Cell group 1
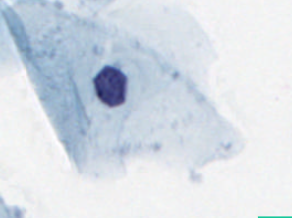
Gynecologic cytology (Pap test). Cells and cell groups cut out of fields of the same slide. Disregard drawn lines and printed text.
The finding here is superficial squamous cell(s).
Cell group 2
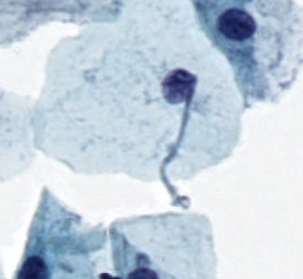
Seen here: Candida spp. (category: organism).
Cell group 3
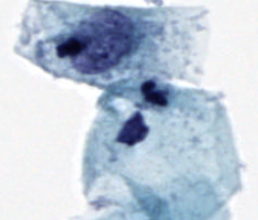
Interpretation: superficial squamous cell(s).
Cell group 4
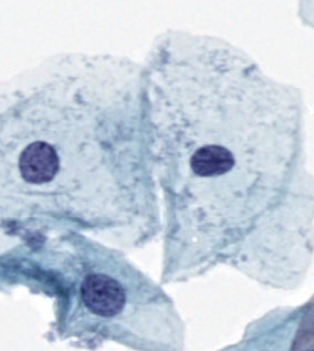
The finding here is intermediate squamous cell(s).
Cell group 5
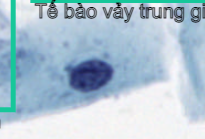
Intermediate squamous cell(s). Category: normal cellular component.